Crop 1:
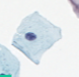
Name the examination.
Papanicolaou-stained cervical cytology.
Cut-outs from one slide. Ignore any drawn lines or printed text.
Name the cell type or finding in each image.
Interpretation: intermediate squamous cell(s).
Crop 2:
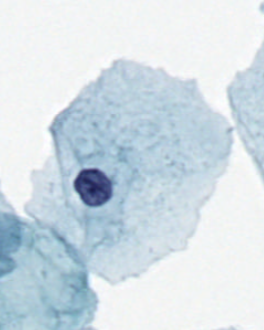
This shows intermediate squamous cell(s).
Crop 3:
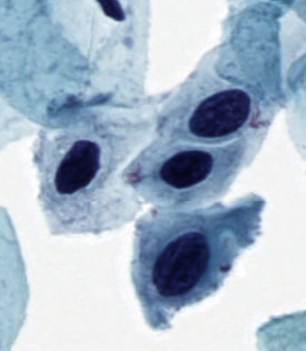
The finding here is ASC-H.
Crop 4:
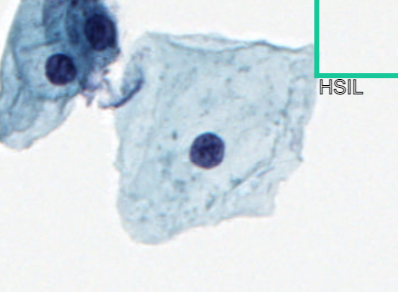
Interpretation: intermediate squamous cell(s).
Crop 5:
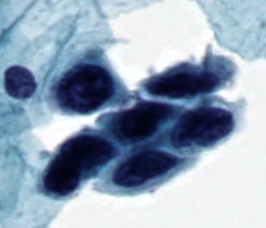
HSIL.